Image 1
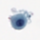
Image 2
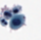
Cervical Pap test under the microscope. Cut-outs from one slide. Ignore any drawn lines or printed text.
Image 1: basal cell(s)
Image 2: squamous metaplasia